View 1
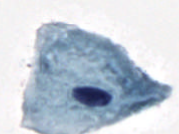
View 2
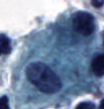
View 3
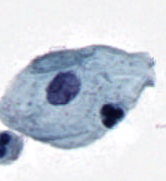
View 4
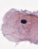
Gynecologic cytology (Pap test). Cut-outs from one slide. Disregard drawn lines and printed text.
View 1: intermediate squamous cell(s)
View 2: atypical squamous cells of undetermined significance (ASC-US)
View 3: intermediate squamous cell(s)
View 4: superficial squamous cell(s)